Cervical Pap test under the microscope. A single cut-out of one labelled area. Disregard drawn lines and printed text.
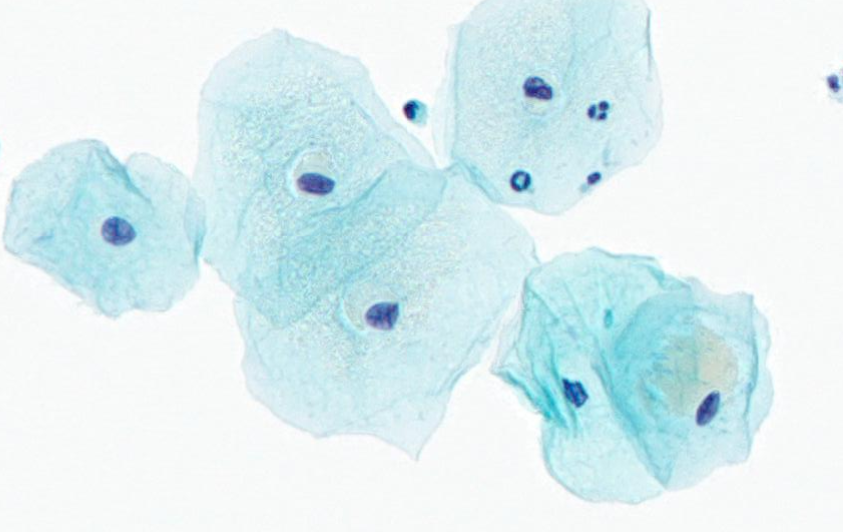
Finding: intermediate squamous cell(s)
Category: normal cellular component